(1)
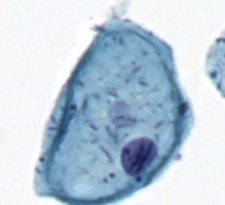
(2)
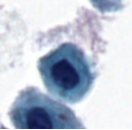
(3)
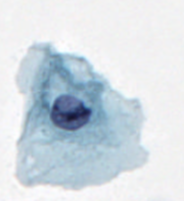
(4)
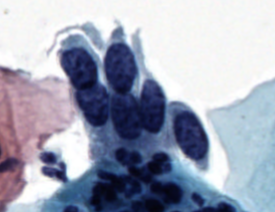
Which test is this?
Papanicolaou-stained cervical cytology.
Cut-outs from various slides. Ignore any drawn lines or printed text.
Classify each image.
Image 1: pregnancy-associated change
Image 2: squamous metaplasia
Image 3: intermediate squamous cell(s)
Image 4: atypical glandular cells, favor neoplastic